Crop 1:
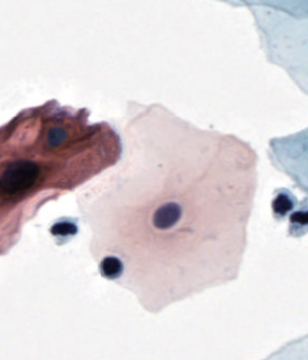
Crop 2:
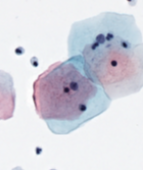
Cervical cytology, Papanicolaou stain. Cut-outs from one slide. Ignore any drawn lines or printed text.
Crop 1: superficial squamous cell(s)
Crop 2: superficial squamous cell(s)